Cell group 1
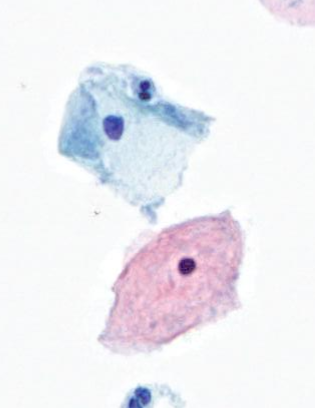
Cervical cytology, Papanicolaou stain.
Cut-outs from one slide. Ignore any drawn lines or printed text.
Read as superficial squamous cell(s).
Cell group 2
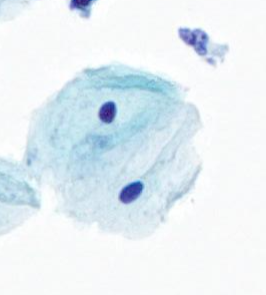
Superficial squamous cell(s).
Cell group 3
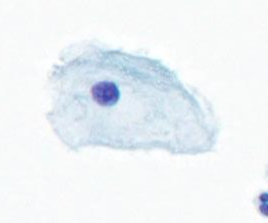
Read as intermediate squamous cell(s).
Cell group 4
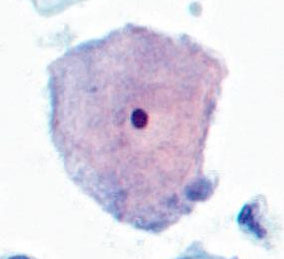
Shift in flora suggestive of bacterial vaginosis. Category: organism.
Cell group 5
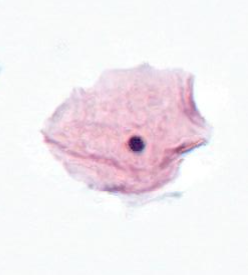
This shows superficial squamous cell(s).